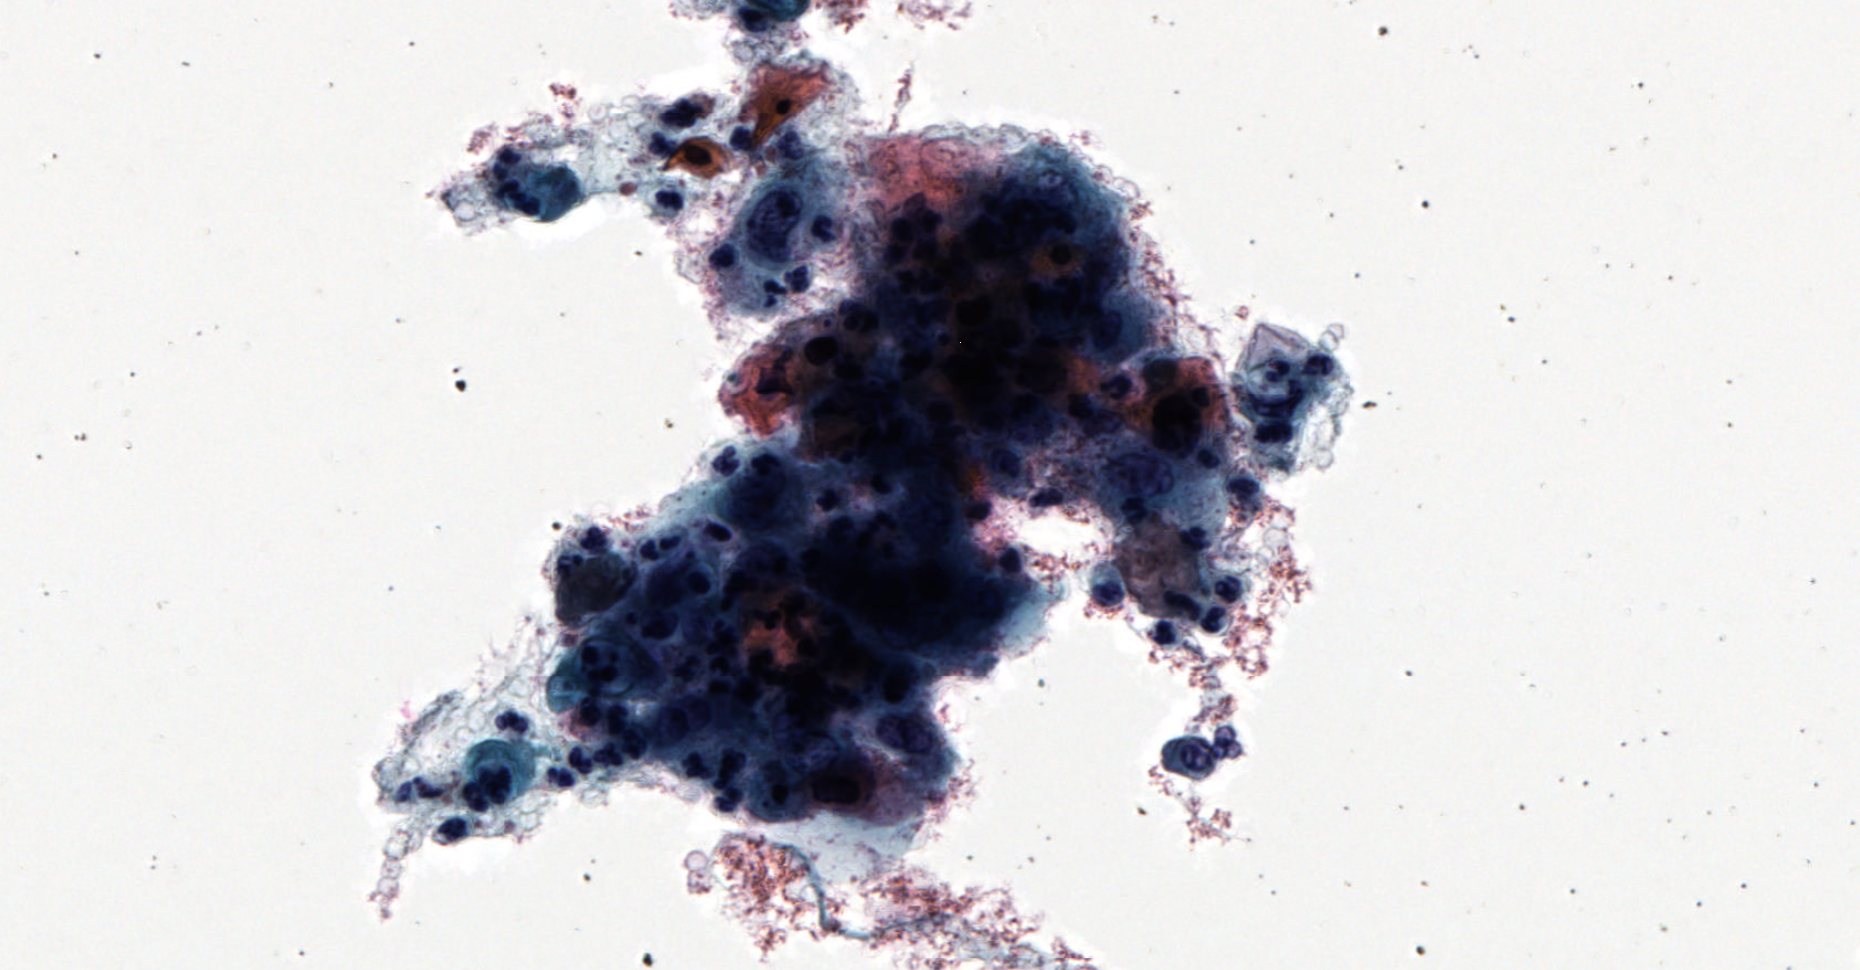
Gynecologic cytology (Pap test).
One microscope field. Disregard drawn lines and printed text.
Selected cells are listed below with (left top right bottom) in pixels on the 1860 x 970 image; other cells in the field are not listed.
1. Squamous cell carcinoma: (599 29 903 380)